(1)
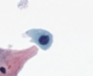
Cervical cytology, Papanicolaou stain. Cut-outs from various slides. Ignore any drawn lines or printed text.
Read as atypical squamous cells of undetermined significance (ASC-US).
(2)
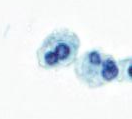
The finding here is polymorphonuclear neutrophil(s).
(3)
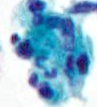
The finding here is polymorphonuclear neutrophil(s).
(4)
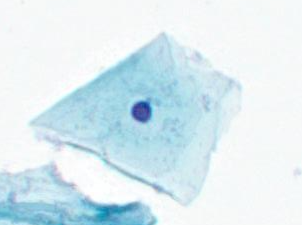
This shows superficial squamous cell(s).
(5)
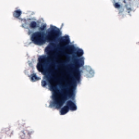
Adenocarcinoma, NOS.
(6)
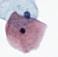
Superficial squamous cell(s).
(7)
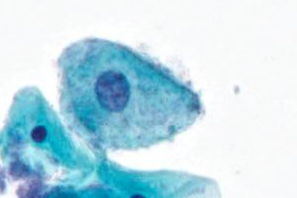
Gardnerella vaginalis.
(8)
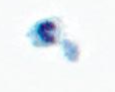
This shows polymorphonuclear neutrophil(s).